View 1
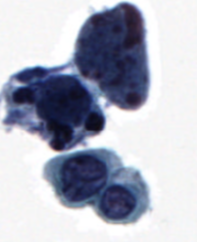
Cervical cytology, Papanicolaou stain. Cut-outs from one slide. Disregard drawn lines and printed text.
Finding: high-grade squamous intraepithelial lesion (HSIL)
Category: epithelial cell abnormality, squamous
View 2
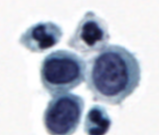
Finding: high-grade squamous intraepithelial lesion (HSIL)
Category: epithelial cell abnormality, squamous